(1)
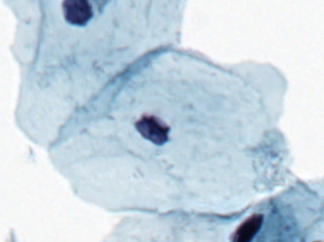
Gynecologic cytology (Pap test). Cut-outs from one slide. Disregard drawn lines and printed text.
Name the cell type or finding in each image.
Read as superficial squamous cell(s).
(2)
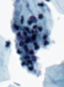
This shows neutrophil(s).
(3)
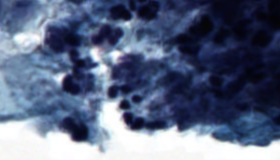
Read as neutrophil(s).
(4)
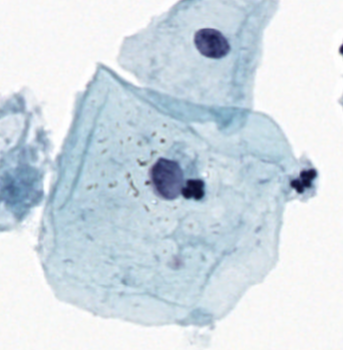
Intermediate squamous cell(s). Category: normal cellular component.